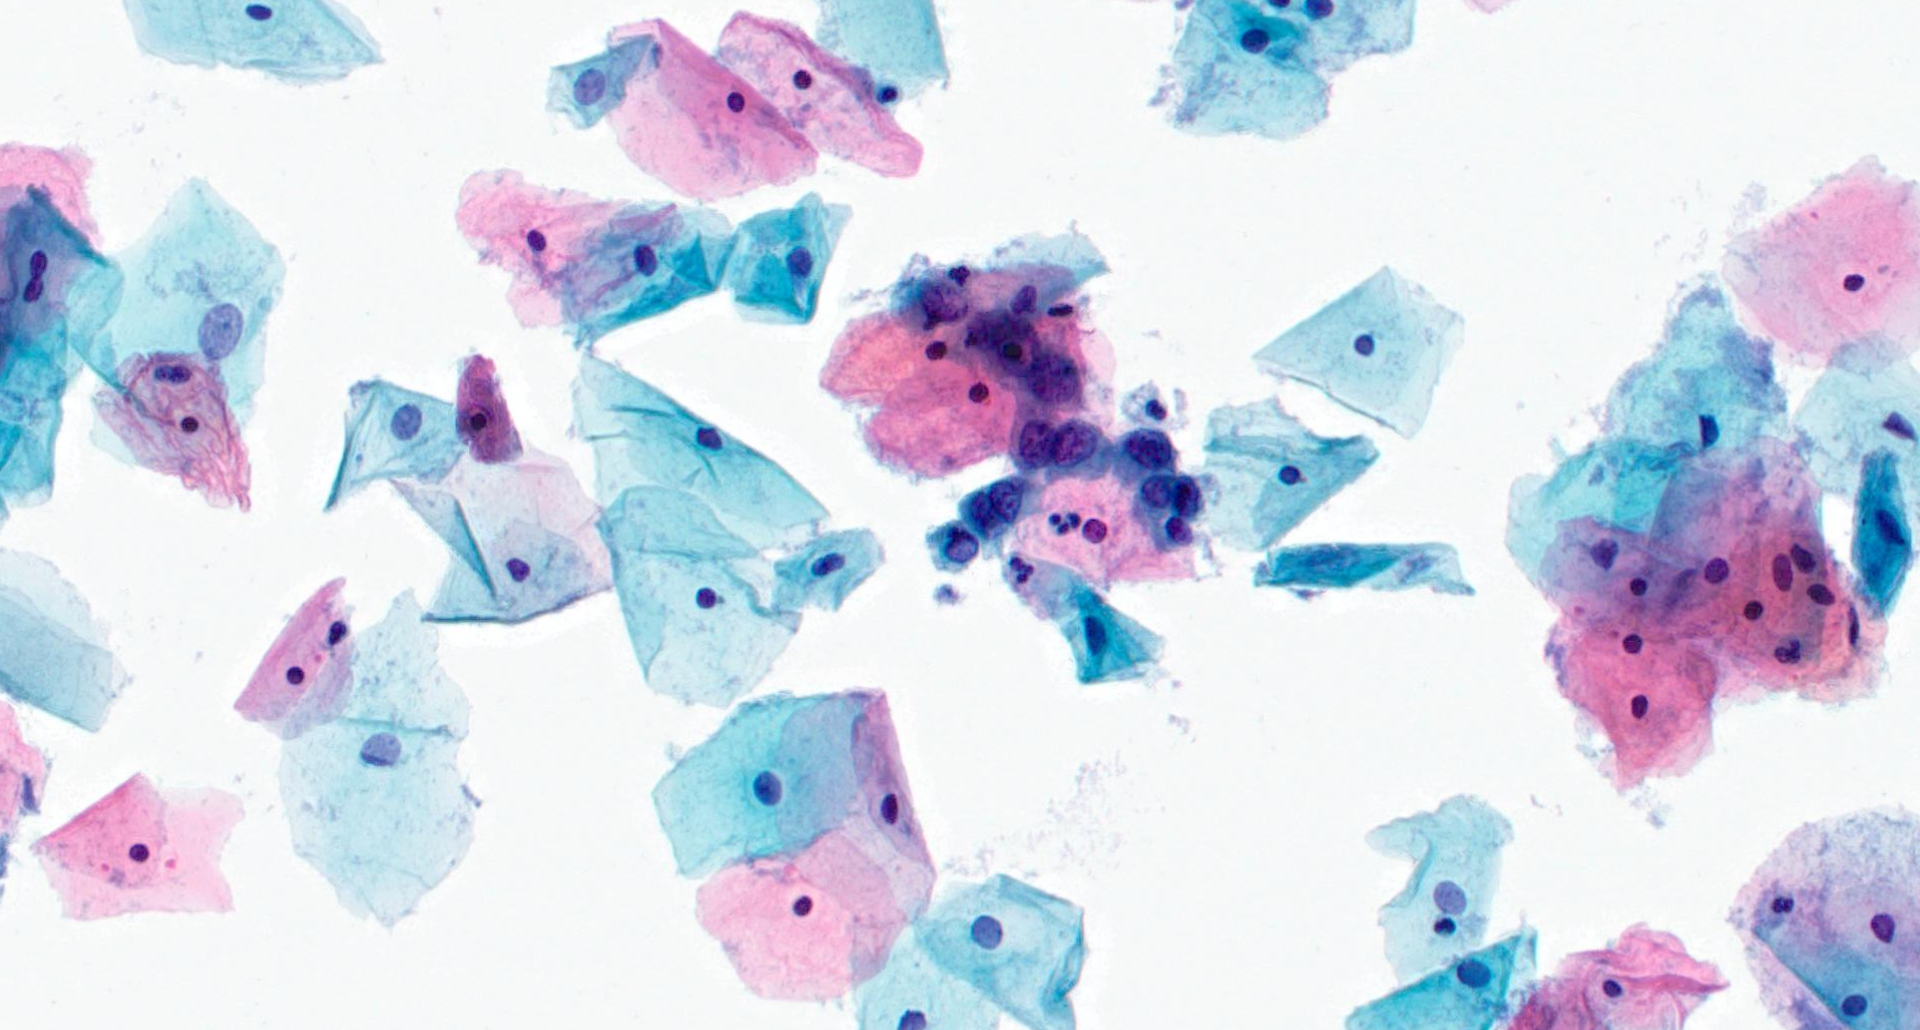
Gynecologic cytology (Pap test).
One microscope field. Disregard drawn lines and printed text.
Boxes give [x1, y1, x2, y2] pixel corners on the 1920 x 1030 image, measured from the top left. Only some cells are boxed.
- [36, 162, 318, 437]: intermediate squamous cell(s)
- [246, 568, 526, 947]: intermediate squamous cell(s)
- [325, 358, 483, 514]: intermediate squamous cell(s)
- [521, 15, 663, 151]: intermediate squamous cell(s)
- [862, 243, 1227, 591]: ASC-H
- [1243, 252, 1484, 448]: superficial squamous cell(s)